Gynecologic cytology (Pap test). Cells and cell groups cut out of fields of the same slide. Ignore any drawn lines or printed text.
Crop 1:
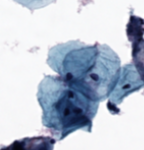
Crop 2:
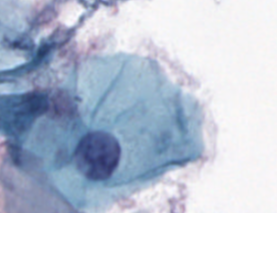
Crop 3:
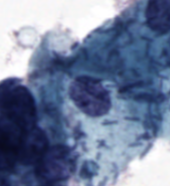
{"crop_1": "intermediate squamous cell(s)", "crop_2": "intermediate squamous cell(s)", "crop_3": "intermediate squamous cell(s)"}